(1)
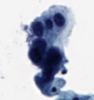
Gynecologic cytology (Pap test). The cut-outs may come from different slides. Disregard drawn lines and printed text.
Seen here: atypical squamous cells, cannot exclude HSIL (ASC-H) (category: epithelial cell abnormality, squamous).
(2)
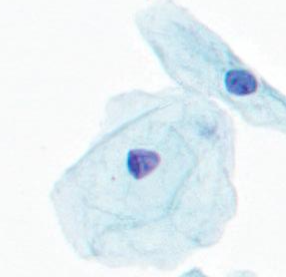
This shows intermediate squamous cell(s).
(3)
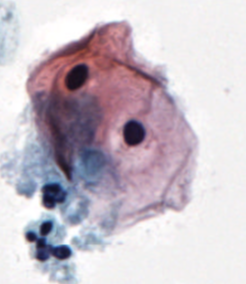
Superficial squamous cell(s).